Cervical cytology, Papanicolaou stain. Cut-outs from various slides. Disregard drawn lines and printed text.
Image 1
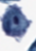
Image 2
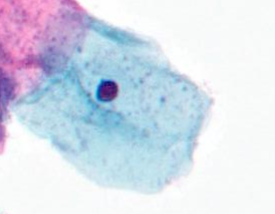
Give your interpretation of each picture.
Image 1: Gardnerella vaginalis (shift in flora suggestive of bacterial vaginosis)
Image 2: superficial squamous cell(s)